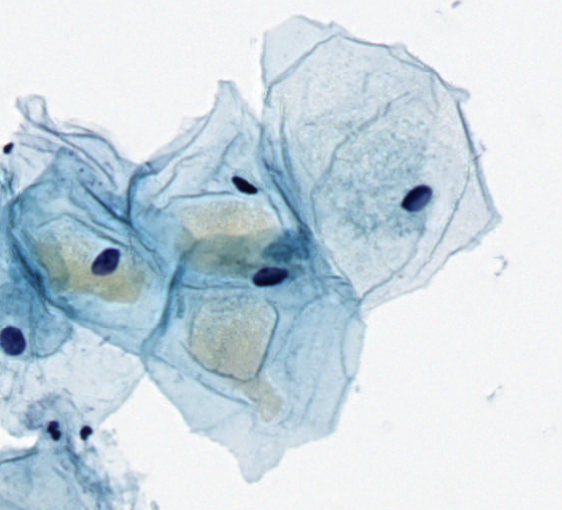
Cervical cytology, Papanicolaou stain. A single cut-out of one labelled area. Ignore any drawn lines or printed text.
Finding: superficial squamous cell(s)
Category: normal cellular component